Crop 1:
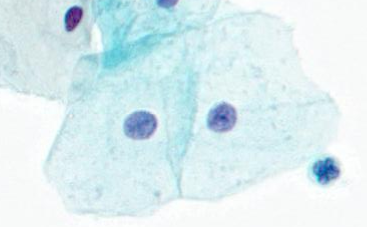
Cervical cytology, Papanicolaou stain.
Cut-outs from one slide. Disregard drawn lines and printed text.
The finding here is intermediate squamous cell(s).
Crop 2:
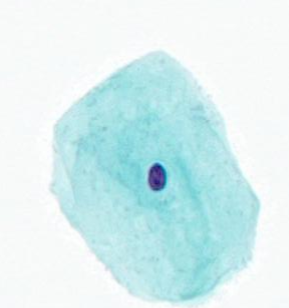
Interpretation: superficial squamous cell(s).
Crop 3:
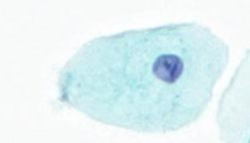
Intermediate squamous cell(s). Category: normal cellular component.